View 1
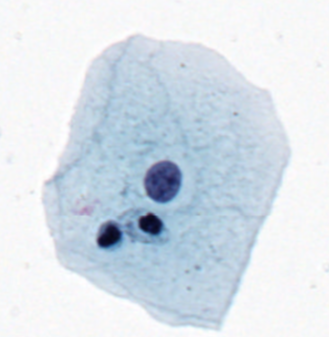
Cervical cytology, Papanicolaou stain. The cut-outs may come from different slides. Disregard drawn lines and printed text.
Finding: intermediate squamous cell(s)
Category: normal cellular component
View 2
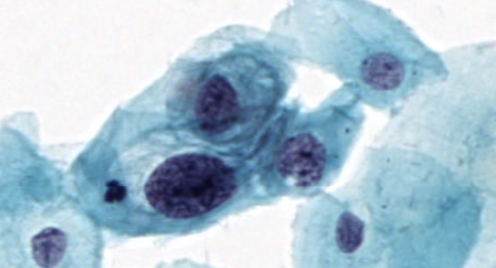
Finding: low-grade squamous intraepithelial lesion (LSIL)
Category: epithelial cell abnormality, squamous
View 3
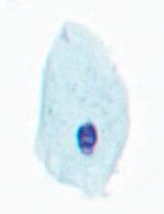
Finding: superficial squamous cell(s)
Category: normal cellular component
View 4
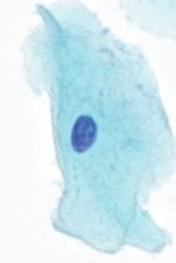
Finding: intermediate squamous cell(s)
Category: normal cellular component
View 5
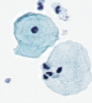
Finding: intermediate squamous cell(s)
Category: normal cellular component